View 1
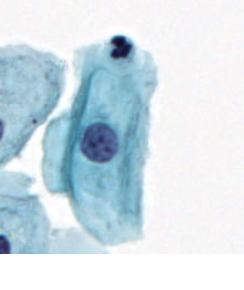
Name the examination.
Pap test, light microscopy.
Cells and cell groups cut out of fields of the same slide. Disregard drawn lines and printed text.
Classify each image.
Intermediate squamous cell(s). Category: normal cellular component.
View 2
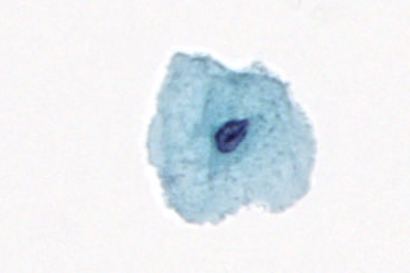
The finding here is intermediate squamous cell(s).